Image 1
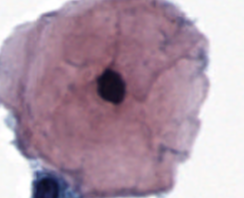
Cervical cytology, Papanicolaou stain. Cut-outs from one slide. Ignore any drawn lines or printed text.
This shows superficial squamous cell(s).
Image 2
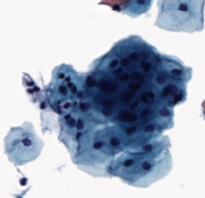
Interpretation: intermediate squamous cell(s).
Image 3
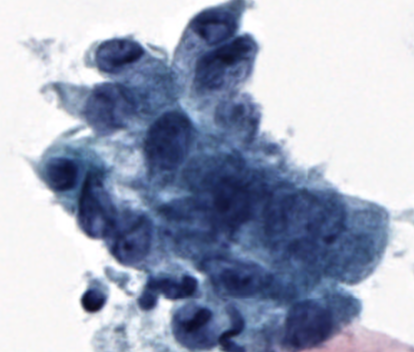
Interpretation: endocervical cell(s).
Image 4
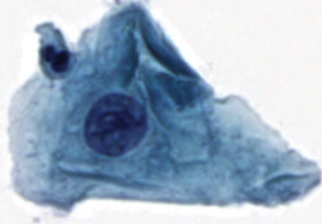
Read as intermediate squamous cell(s).
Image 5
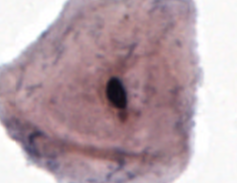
Superficial squamous cell(s).